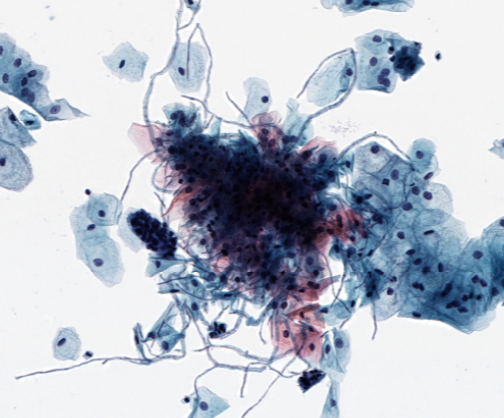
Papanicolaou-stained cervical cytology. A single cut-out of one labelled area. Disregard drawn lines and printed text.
Finding: fungal organisms morphologically consistent with Candida spp.
Category: organism